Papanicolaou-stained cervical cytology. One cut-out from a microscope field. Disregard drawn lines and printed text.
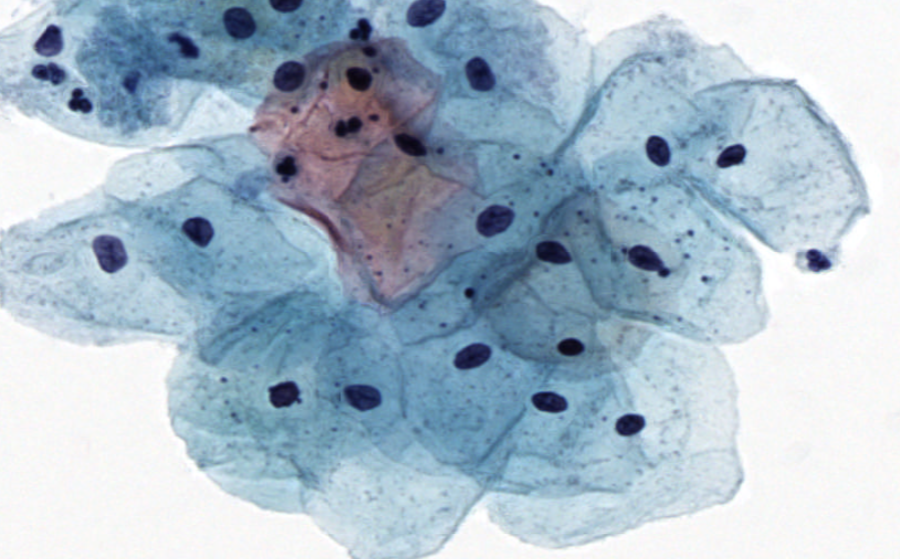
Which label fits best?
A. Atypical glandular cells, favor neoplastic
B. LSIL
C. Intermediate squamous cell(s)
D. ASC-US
C. Intermediate squamous cell(s)